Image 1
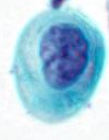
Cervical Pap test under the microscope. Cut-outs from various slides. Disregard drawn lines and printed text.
This shows high-grade squamous intraepithelial lesion (HSIL).
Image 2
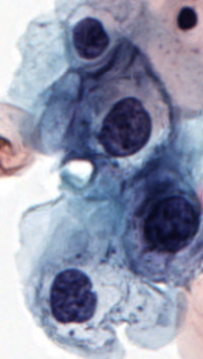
LSIL.
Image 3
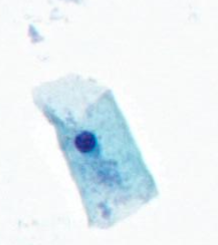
The finding here is superficial squamous cell(s).
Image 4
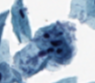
Interpretation: Gardnerella vaginalis (shift in flora suggestive of bacterial vaginosis).
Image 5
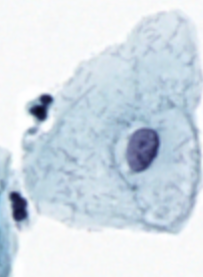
Seen here: intermediate squamous cell(s) (category: normal cellular component).
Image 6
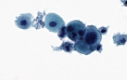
Seen here: parabasal cell(s) (category: normal cellular component).